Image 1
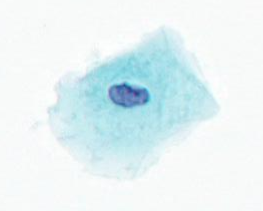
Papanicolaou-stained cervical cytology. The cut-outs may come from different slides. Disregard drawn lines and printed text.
The finding here is intermediate squamous cell(s).
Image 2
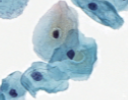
The finding here is intermediate squamous cell(s).
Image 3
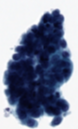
This shows endometrial cells.
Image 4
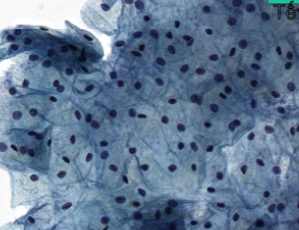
Seen here: intermediate squamous cell(s) (category: normal cellular component).
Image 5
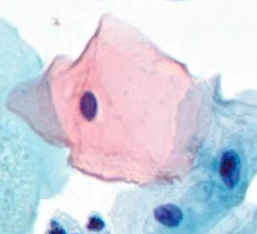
Superficial squamous cell(s).
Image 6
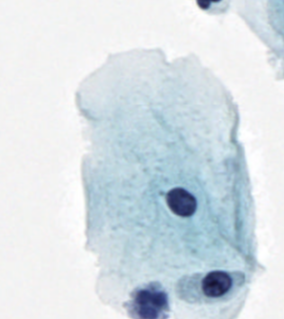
Superficial squamous cell(s). Category: normal cellular component.